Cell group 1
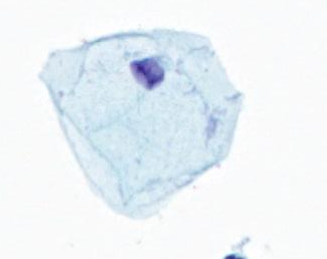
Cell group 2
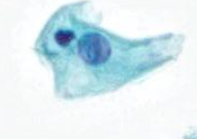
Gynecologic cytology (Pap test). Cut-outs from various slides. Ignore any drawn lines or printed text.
Cell group 1: intermediate squamous cell(s)
Cell group 2: squamous metaplasia